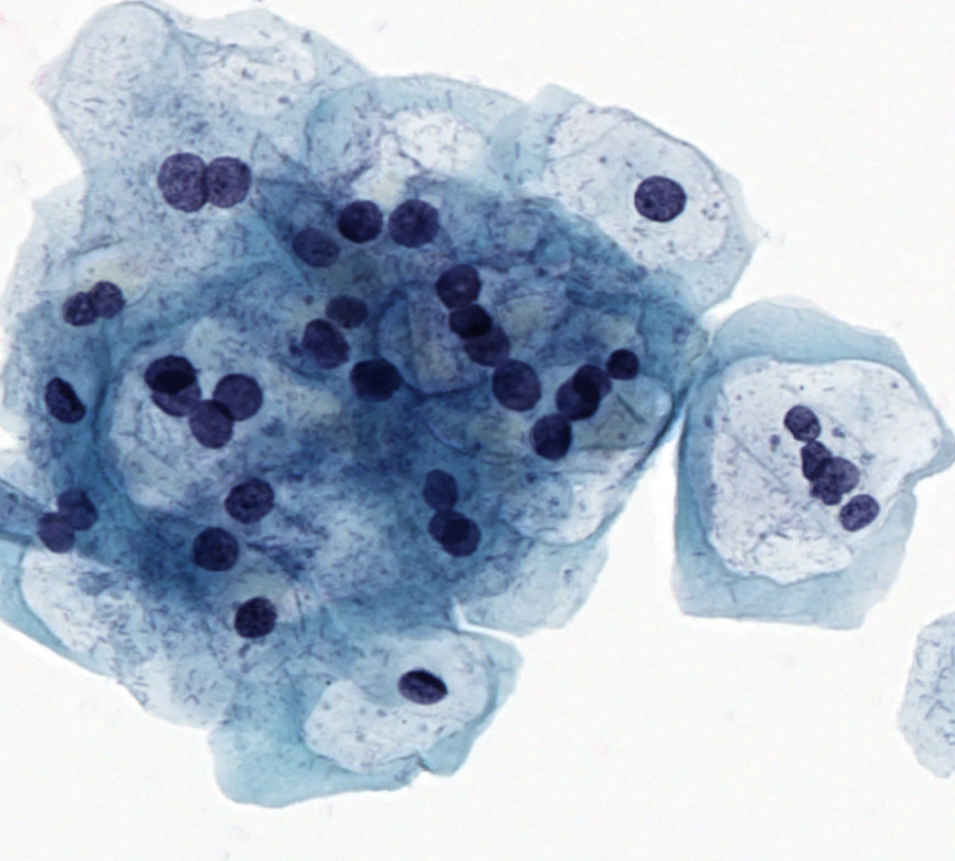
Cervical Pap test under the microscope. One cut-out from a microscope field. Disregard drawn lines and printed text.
{"finding": "ASC-US", "category": "epithelial cell abnormality, squamous"}